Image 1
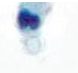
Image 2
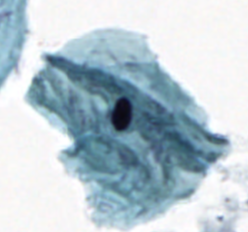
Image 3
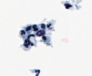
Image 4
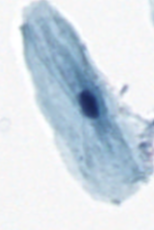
Cervical Pap test under the microscope.
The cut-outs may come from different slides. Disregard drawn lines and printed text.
Image 1: neutrophil(s)
Image 2: superficial squamous cell(s)
Image 3: neutrophil(s)
Image 4: superficial squamous cell(s)